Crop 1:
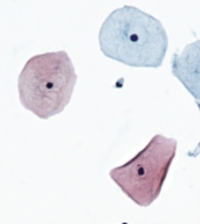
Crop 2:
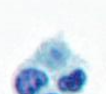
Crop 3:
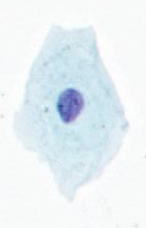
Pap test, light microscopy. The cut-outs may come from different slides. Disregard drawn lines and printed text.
Crop 1: superficial squamous cell(s)
Crop 2: Trichomonas vaginalis
Crop 3: intermediate squamous cell(s)